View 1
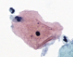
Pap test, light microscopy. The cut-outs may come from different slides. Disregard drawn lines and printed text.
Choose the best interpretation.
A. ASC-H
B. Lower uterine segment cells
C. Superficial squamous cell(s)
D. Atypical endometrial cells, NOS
C. Superficial squamous cell(s)
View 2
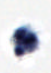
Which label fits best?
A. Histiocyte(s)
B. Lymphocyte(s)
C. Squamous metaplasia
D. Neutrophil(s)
D. Neutrophil(s)